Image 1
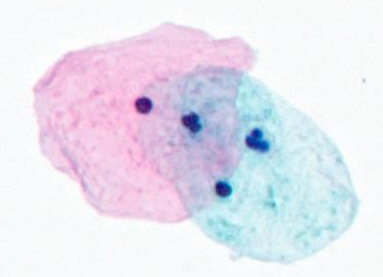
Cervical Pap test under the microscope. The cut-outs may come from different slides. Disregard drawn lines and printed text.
Seen here: superficial squamous cell(s) (category: normal cellular component).
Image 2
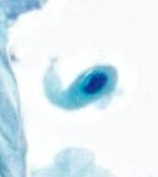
This shows squamous metaplasia.
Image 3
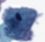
Interpretation: Gardnerella vaginalis (shift in flora suggestive of bacterial vaginosis).
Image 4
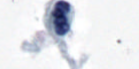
Interpretation: neutrophil(s).
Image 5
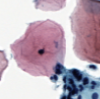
Seen here: superficial squamous cell(s) (category: normal cellular component).
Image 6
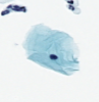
Intermediate squamous cell(s). Category: normal cellular component.
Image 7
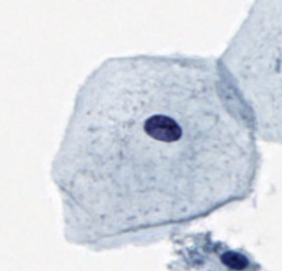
Read as superficial squamous cell(s).
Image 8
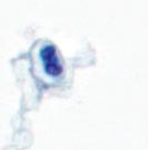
Neutrophil(s).